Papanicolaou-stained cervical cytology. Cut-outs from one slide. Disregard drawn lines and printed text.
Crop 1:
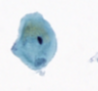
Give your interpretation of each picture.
Intermediate squamous cell(s).
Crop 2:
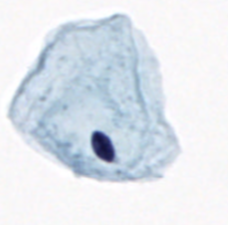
The finding here is intermediate squamous cell(s).
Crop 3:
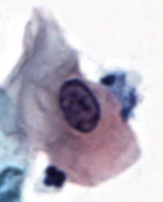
Low-grade squamous intraepithelial lesion (LSIL). Category: epithelial cell abnormality, squamous.
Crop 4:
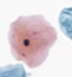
Superficial squamous cell(s). Category: normal cellular component.
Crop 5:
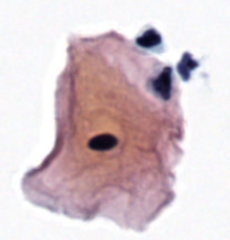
Read as superficial squamous cell(s).